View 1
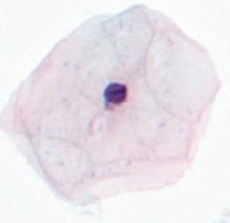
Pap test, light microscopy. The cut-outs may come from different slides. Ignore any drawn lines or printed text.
Superficial squamous cell(s). Category: normal cellular component.
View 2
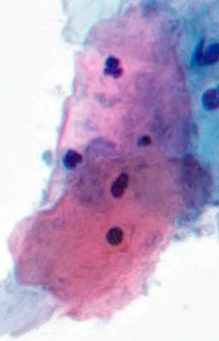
Read as superficial squamous cell(s).
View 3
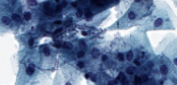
Interpretation: Candida spp.
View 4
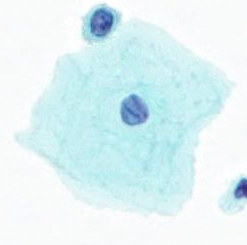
The finding here is intermediate squamous cell(s).